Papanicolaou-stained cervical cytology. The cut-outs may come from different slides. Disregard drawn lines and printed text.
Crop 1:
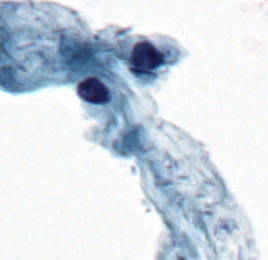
Finding: intermediate squamous cell(s)
Category: normal cellular component
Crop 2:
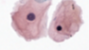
Finding: superficial squamous cell(s)
Category: normal cellular component
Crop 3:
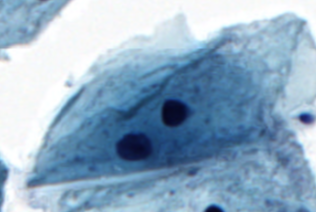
Finding: superficial squamous cell(s)
Category: normal cellular component